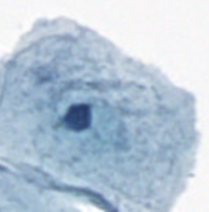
Cervical cytology, Papanicolaou stain.
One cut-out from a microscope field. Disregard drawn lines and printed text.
Intermediate squamous cell(s).